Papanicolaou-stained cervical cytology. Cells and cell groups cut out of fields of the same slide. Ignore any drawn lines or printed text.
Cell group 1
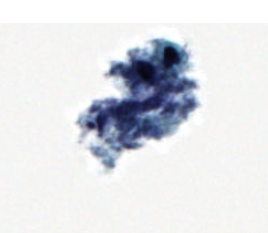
The finding here is neutrophil(s).
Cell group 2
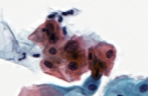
ASC-US. Category: epithelial cell abnormality, squamous.